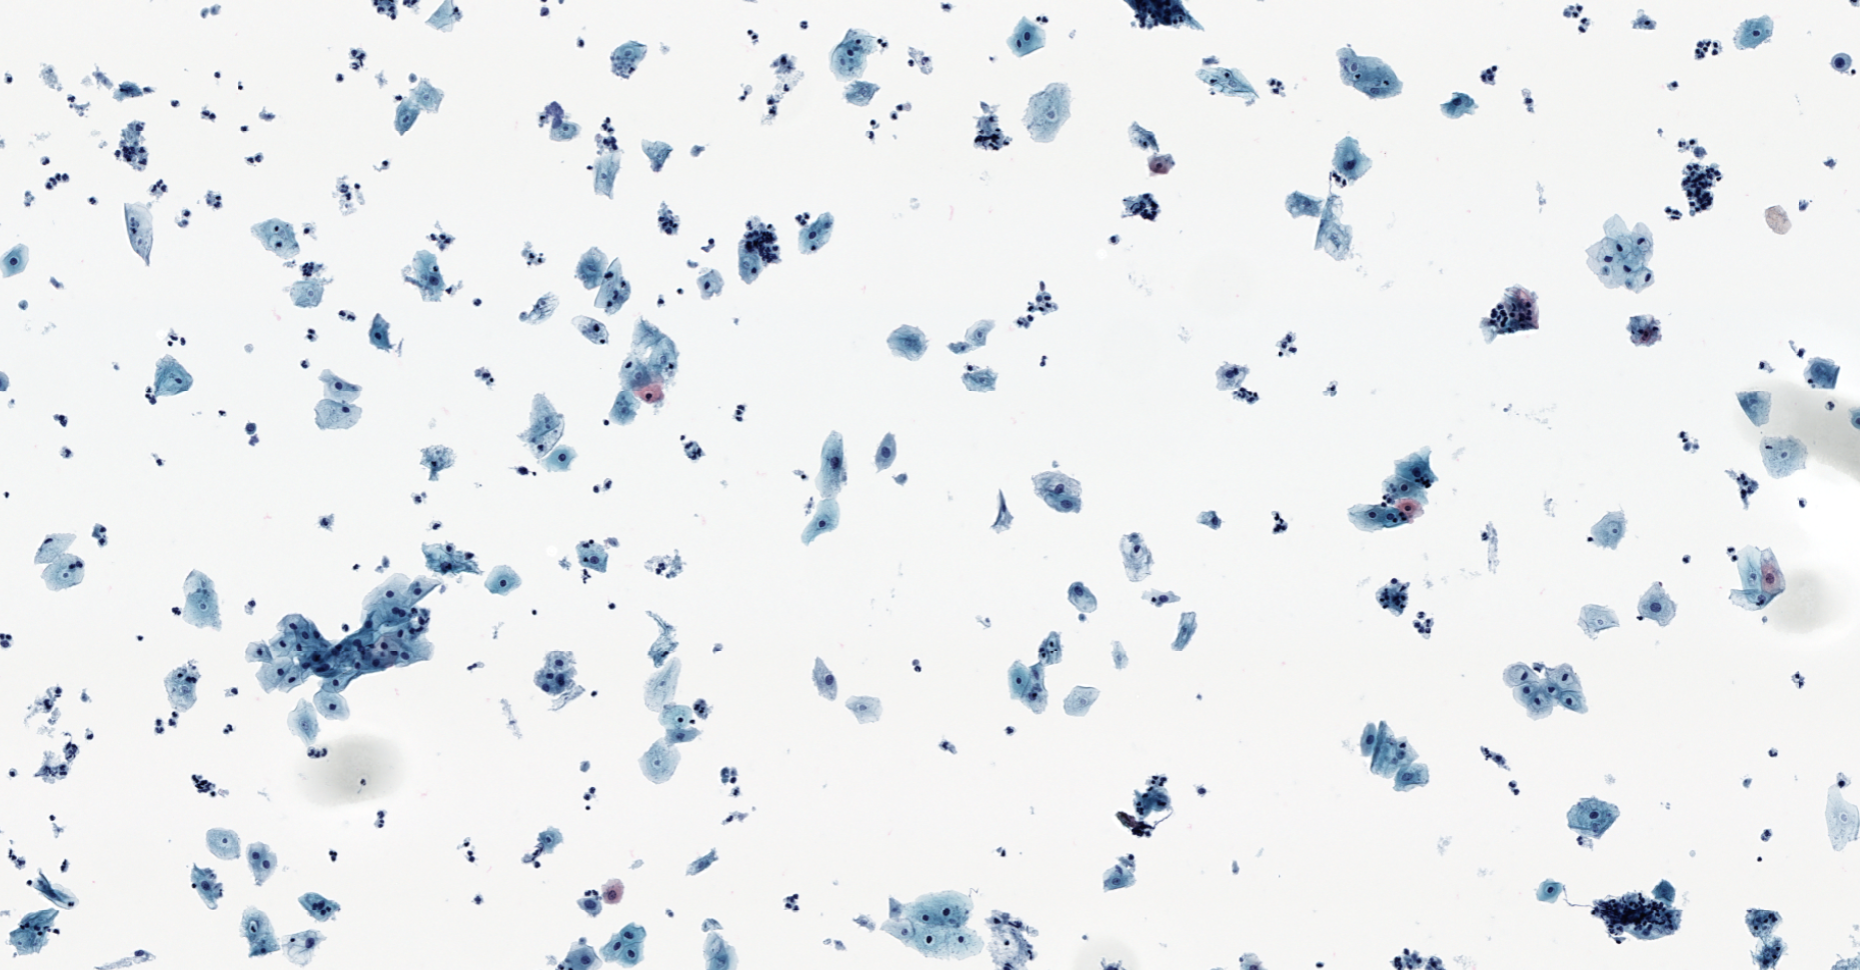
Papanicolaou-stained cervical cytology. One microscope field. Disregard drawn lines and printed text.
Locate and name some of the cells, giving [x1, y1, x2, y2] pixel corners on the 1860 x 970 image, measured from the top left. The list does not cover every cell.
1. Squamous metaplasia: [843, 390, 966, 525]